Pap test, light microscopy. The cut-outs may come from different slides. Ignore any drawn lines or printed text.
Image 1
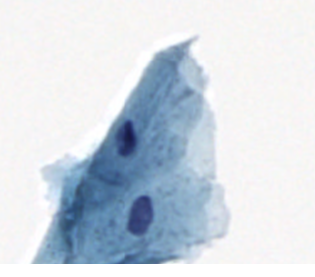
Finding: intermediate squamous cell(s)
Category: normal cellular component
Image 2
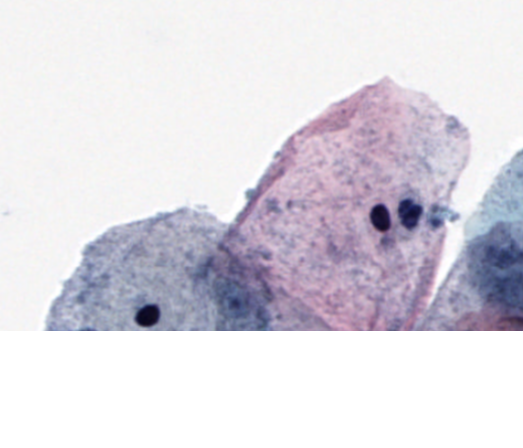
Finding: Gardnerella vaginalis (shift in flora suggestive of bacterial vaginosis)
Category: organism
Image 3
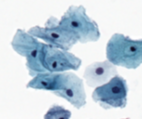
Finding: intermediate squamous cell(s)
Category: normal cellular component